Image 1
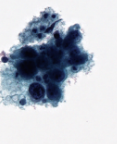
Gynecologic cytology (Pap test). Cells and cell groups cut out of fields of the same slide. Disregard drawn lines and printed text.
Seen here: atypical glandular cells, favor neoplastic (category: epithelial cell abnormality, glandular).
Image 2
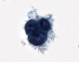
Read as adenocarcinoma, NOS.